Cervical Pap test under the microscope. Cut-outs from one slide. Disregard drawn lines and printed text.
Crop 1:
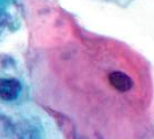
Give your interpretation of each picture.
Seen here: superficial squamous cell(s) (category: normal cellular component).
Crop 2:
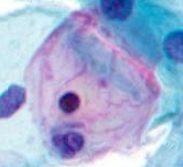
Interpretation: superficial squamous cell(s).
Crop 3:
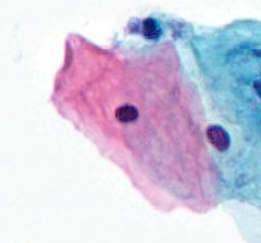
This shows superficial squamous cell(s).
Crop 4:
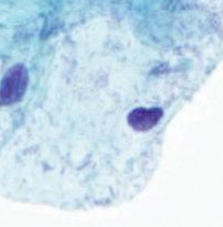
Gardnerella vaginalis. Category: organism.
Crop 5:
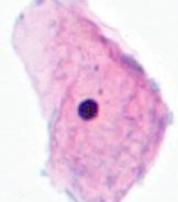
Superficial squamous cell(s).
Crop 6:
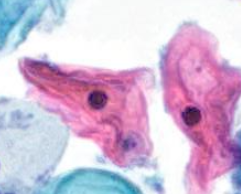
Seen here: superficial squamous cell(s) (category: normal cellular component).
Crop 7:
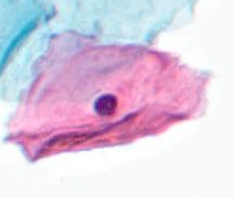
The finding here is superficial squamous cell(s).
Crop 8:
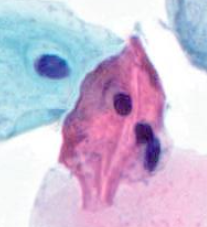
Interpretation: superficial squamous cell(s).